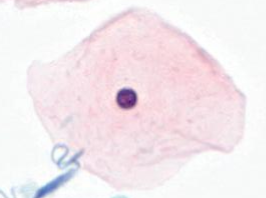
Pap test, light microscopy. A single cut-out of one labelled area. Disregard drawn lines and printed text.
Interpretation: superficial squamous cell(s).